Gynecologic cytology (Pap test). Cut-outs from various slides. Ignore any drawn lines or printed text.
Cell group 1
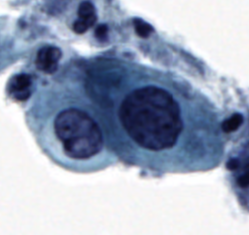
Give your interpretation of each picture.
Interpretation: ASC-H.
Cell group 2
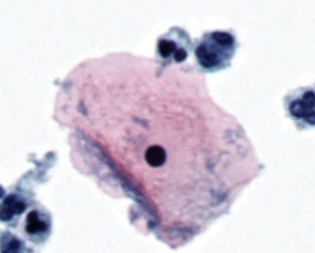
The finding here is superficial squamous cell(s).
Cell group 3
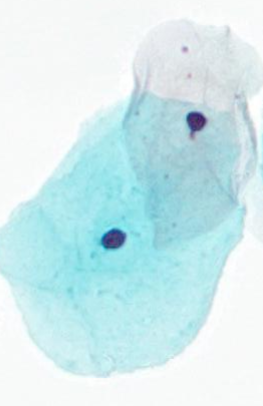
Superficial squamous cell(s). Category: normal cellular component.
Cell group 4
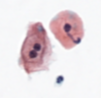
Read as superficial squamous cell(s).
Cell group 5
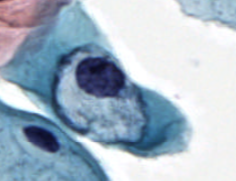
The finding here is low-grade squamous intraepithelial lesion (LSIL).